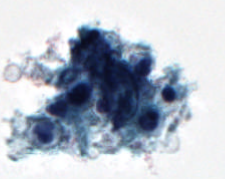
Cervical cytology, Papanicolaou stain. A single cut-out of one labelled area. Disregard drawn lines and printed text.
{"finding": "HSIL", "category": "epithelial cell abnormality, squamous"}